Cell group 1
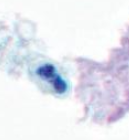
Cervical cytology, Papanicolaou stain.
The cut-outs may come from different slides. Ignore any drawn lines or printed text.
Read as polymorphonuclear neutrophil(s).
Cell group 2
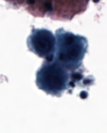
This shows cellular changes consistent with herpes simplex virus.
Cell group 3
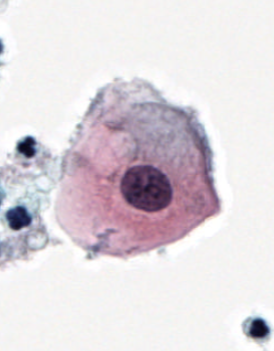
This shows intermediate squamous cell(s).
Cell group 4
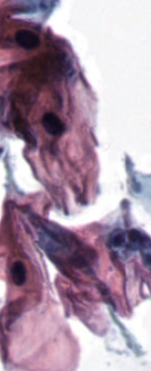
The finding here is superficial squamous cell(s).
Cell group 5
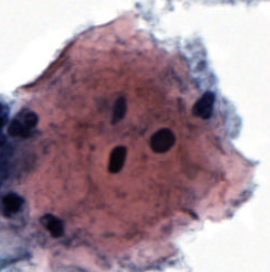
Superficial squamous cell(s).
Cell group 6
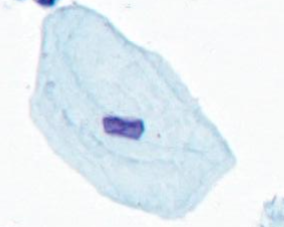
Interpretation: intermediate squamous cell(s).
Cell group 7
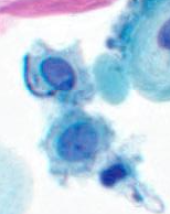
The finding here is squamous metaplasia.
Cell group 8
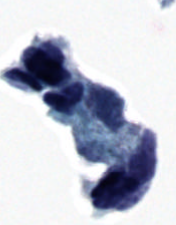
Seen here: atypical squamous cells, cannot exclude HSIL (ASC-H) (category: epithelial cell abnormality, squamous).